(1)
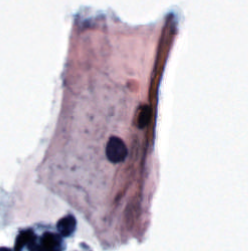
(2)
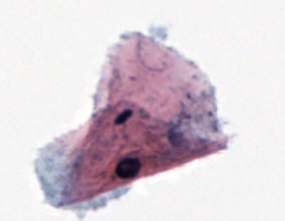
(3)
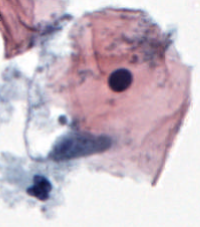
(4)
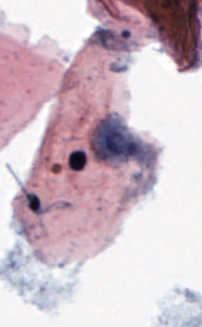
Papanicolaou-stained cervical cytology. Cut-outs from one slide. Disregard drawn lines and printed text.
Image 1: superficial squamous cell(s)
Image 2: superficial squamous cell(s)
Image 3: superficial squamous cell(s)
Image 4: superficial squamous cell(s)